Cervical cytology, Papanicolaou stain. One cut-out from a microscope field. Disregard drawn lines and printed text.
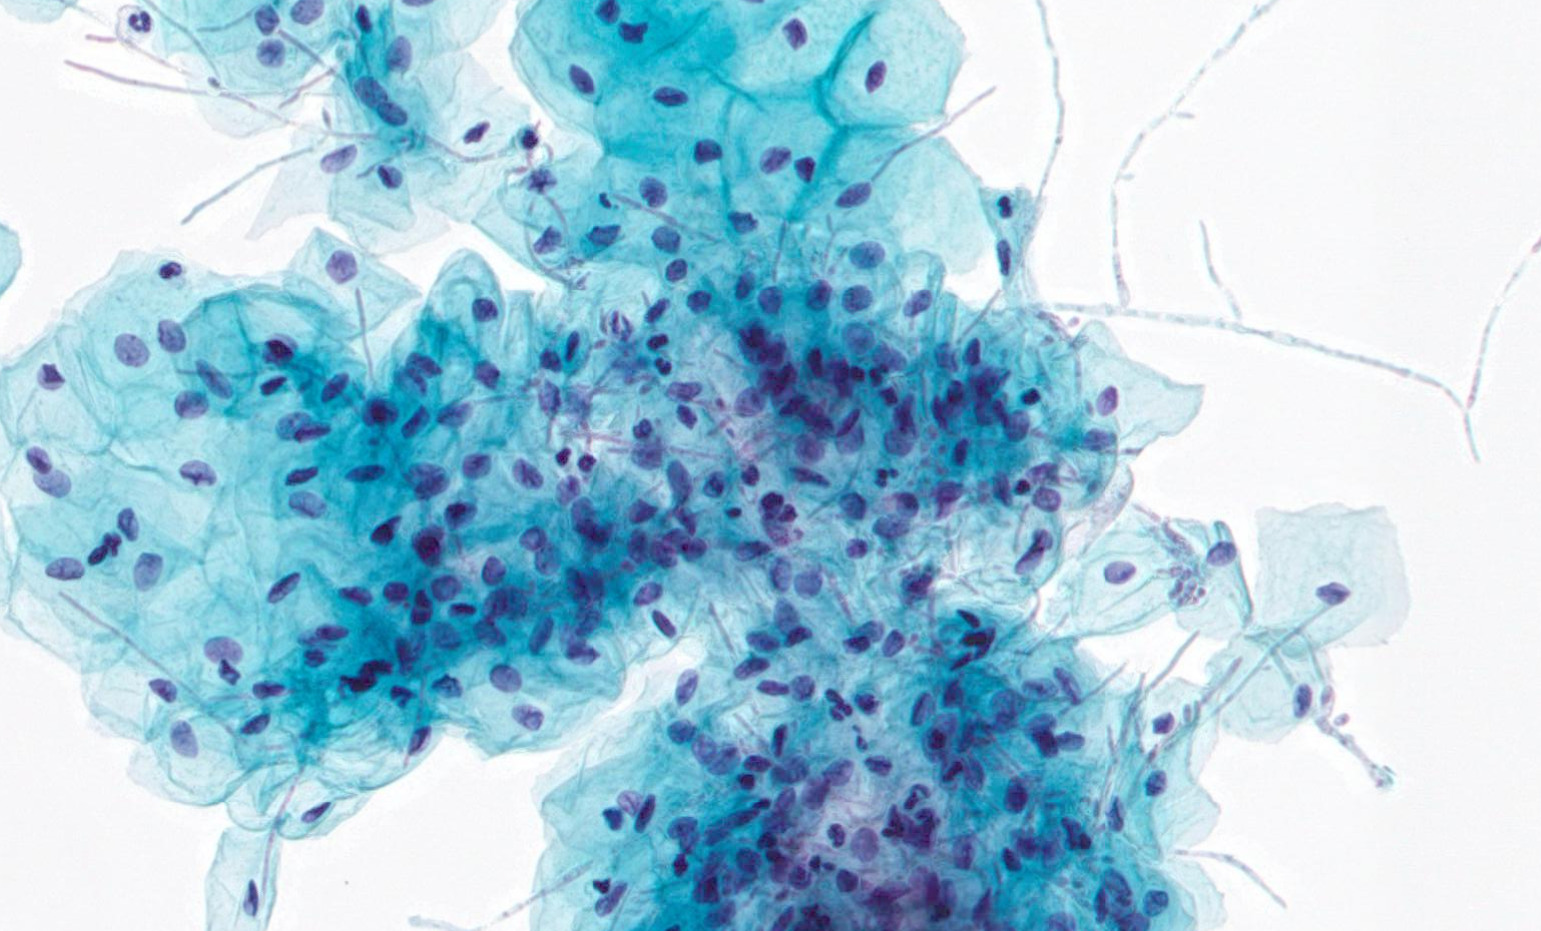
This shows fungal organisms morphologically consistent with Candida spp.